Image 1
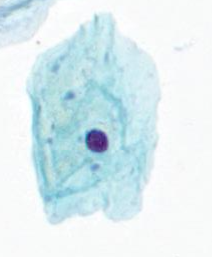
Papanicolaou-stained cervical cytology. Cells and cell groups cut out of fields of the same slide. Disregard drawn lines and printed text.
Read as superficial squamous cell(s).
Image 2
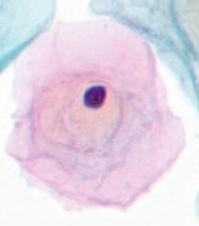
This shows superficial squamous cell(s).
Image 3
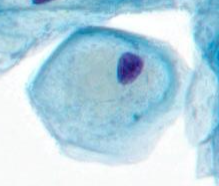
Read as intermediate squamous cell(s).
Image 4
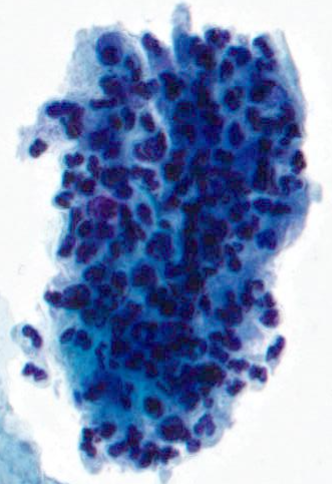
Interpretation: neutrophil(s).
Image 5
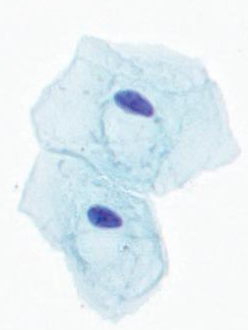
The finding here is intermediate squamous cell(s).
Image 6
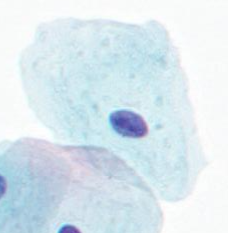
Intermediate squamous cell(s).
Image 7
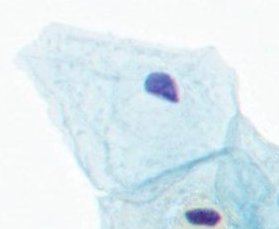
Read as intermediate squamous cell(s).
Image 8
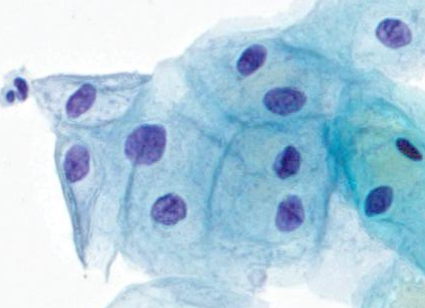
The finding here is intermediate squamous cell(s).